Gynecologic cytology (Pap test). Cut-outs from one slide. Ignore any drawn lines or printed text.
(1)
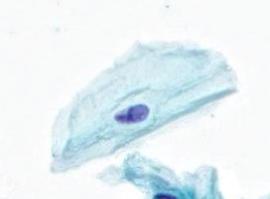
The finding here is intermediate squamous cell(s).
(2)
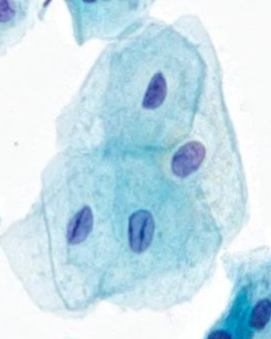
Interpretation: intermediate squamous cell(s).
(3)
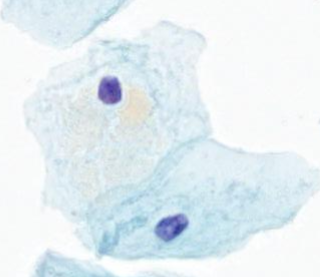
Seen here: intermediate squamous cell(s) (category: normal cellular component).